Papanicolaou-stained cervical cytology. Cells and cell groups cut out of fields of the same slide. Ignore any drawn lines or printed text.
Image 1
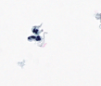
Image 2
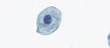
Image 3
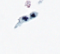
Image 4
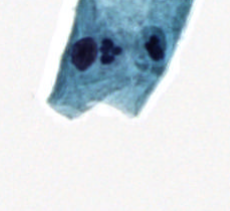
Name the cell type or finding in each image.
Image 1: neutrophil(s)
Image 2: squamous metaplasia
Image 3: neutrophil(s)
Image 4: intermediate squamous cell(s)